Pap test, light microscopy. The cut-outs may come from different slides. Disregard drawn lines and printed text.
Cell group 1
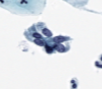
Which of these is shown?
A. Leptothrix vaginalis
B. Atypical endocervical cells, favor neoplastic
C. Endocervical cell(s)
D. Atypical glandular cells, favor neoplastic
C. Endocervical cell(s)
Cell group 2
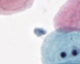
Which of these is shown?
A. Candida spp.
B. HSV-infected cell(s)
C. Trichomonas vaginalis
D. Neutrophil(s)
C. Trichomonas vaginalis
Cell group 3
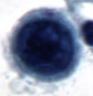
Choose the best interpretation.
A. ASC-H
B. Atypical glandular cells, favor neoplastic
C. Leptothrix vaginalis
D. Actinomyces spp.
A. ASC-H